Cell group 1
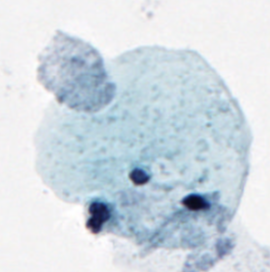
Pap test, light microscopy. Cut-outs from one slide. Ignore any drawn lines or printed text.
Finding: superficial squamous cell(s)
Category: normal cellular component
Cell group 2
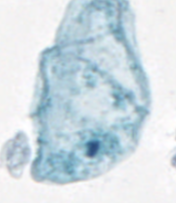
Finding: superficial squamous cell(s)
Category: normal cellular component